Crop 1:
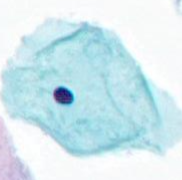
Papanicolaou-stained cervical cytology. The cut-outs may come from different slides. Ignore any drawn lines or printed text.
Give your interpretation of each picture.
This shows superficial squamous cell(s).
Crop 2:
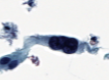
Seen here: HSIL (category: epithelial cell abnormality, squamous).
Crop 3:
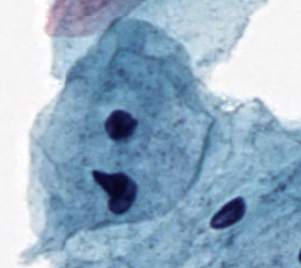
Interpretation: intermediate squamous cell(s).
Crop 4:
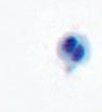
Interpretation: neutrophil(s).
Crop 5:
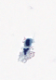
This shows neutrophil(s).
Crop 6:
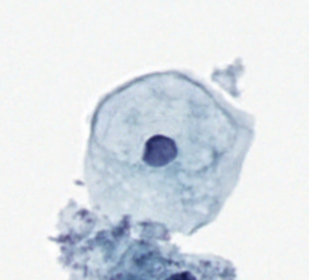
This shows intermediate squamous cell(s).
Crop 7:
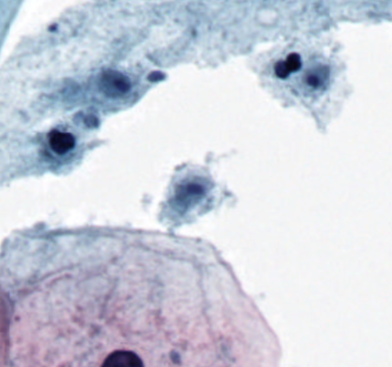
Trichomonas vaginalis.
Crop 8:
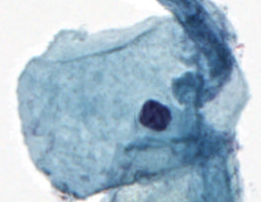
The finding here is superficial squamous cell(s).